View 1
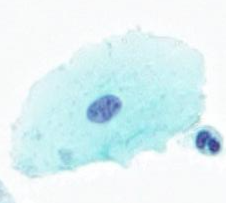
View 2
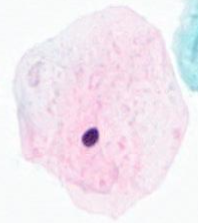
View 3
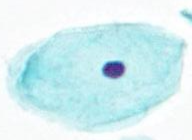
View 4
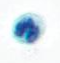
Pap test, light microscopy.
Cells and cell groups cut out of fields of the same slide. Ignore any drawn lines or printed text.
{"view_1": "intermediate squamous cell(s)", "view_2": "superficial squamous cell(s)", "view_3": "superficial squamous cell(s)", "view_4": "neutrophil(s)"}